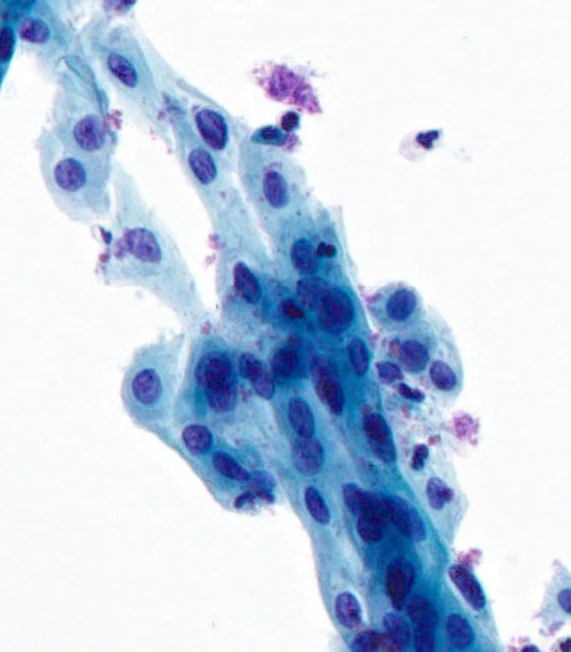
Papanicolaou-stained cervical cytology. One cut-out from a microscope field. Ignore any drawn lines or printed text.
ASC-H.